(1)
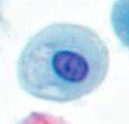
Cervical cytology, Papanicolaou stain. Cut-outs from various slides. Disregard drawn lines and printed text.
Finding: intermediate squamous cell(s)
Category: normal cellular component
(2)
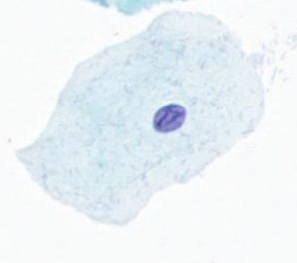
Finding: intermediate squamous cell(s)
Category: normal cellular component
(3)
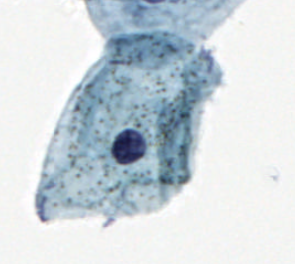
Finding: intermediate squamous cell(s)
Category: normal cellular component
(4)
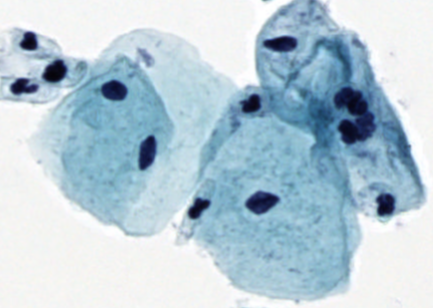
Finding: superficial squamous cell(s)
Category: normal cellular component
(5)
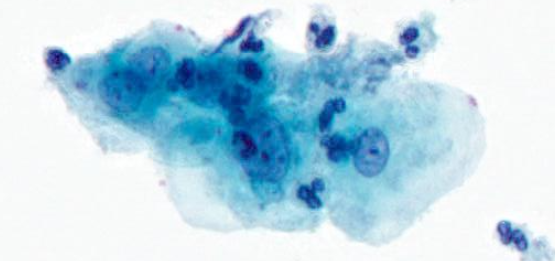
Finding: intermediate squamous cell(s)
Category: normal cellular component
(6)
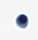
Finding: atypical squamous cells, cannot exclude HSIL (ASC-H)
Category: epithelial cell abnormality, squamous